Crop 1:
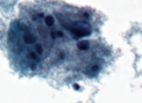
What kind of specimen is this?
Cervical cytology, Papanicolaou stain.
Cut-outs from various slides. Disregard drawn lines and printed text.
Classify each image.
The finding here is atypical endocervical cells, not otherwise specified.
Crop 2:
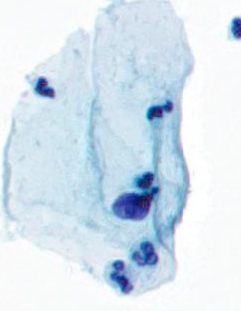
Read as intermediate squamous cell(s).
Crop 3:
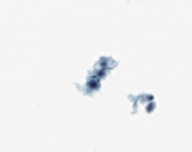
Seen here: Trichomonas vaginalis (category: organism).
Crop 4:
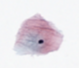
Seen here: superficial squamous cell(s) (category: normal cellular component).
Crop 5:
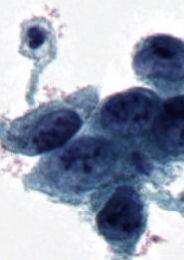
Seen here: HSIL (category: epithelial cell abnormality, squamous).
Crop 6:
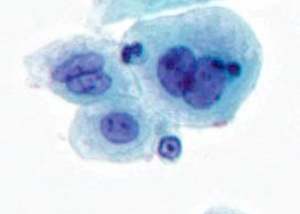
The finding here is HSIL.
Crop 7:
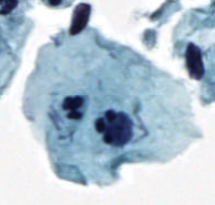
Intermediate squamous cell(s). Category: normal cellular component.
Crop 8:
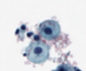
Seen here: parabasal cell(s) (category: normal cellular component).